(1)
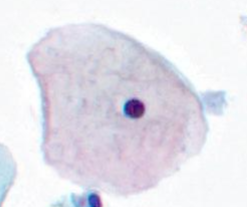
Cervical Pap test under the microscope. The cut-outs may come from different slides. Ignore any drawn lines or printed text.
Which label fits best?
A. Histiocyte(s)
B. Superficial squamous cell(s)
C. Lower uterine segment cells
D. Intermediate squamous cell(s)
B. Superficial squamous cell(s)
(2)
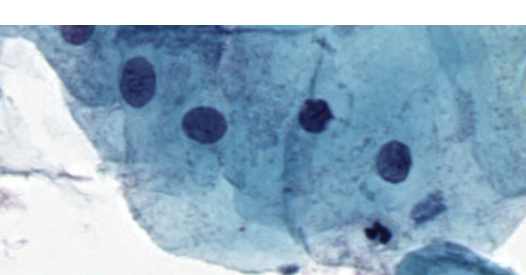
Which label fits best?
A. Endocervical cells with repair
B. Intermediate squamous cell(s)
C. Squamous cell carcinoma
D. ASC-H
B. Intermediate squamous cell(s)